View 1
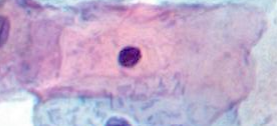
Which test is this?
Pap test, light microscopy.
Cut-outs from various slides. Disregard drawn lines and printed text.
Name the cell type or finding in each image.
Interpretation: superficial squamous cell(s).
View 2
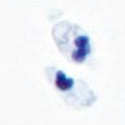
The finding here is polymorphonuclear neutrophil(s).
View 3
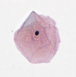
Superficial squamous cell(s).
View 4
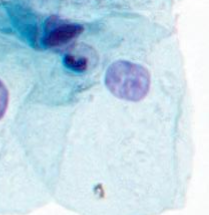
This shows intermediate squamous cell(s).
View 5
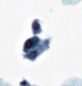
Interpretation: endocervical glandular cell(s).
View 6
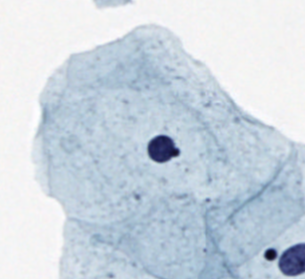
Superficial squamous cell(s). Category: normal cellular component.